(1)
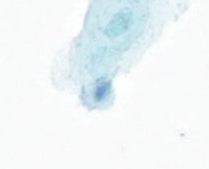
Gynecologic cytology (Pap test).
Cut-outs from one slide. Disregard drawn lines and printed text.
Finding: Trichomonas vaginalis
Category: organism
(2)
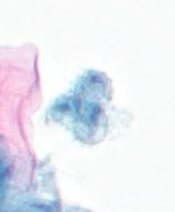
Finding: Trichomonas vaginalis
Category: organism
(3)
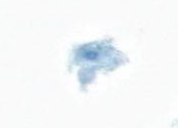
Finding: Trichomonas vaginalis
Category: organism
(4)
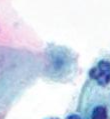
Finding: Trichomonas vaginalis
Category: organism
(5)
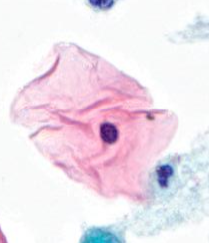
Finding: superficial squamous cell(s)
Category: normal cellular component
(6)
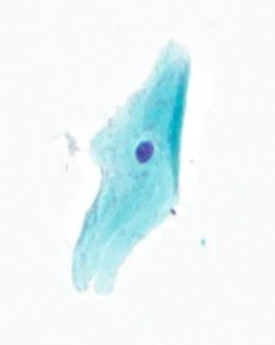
Finding: superficial squamous cell(s)
Category: normal cellular component
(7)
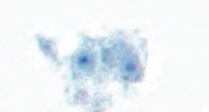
Finding: Trichomonas vaginalis
Category: organism
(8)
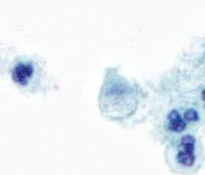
Finding: Trichomonas vaginalis
Category: organism